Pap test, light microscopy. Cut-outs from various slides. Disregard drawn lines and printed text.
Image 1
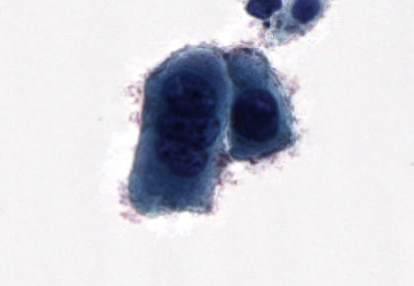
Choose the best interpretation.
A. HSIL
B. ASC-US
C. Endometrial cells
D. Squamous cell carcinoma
A. HSIL
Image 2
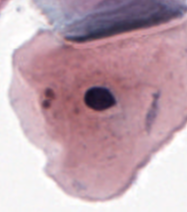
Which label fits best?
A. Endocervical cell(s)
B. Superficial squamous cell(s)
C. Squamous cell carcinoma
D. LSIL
B. Superficial squamous cell(s)
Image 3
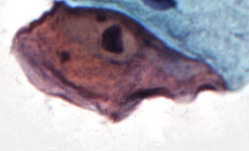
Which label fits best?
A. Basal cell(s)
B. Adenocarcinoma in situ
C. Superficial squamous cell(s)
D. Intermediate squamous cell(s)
C. Superficial squamous cell(s)